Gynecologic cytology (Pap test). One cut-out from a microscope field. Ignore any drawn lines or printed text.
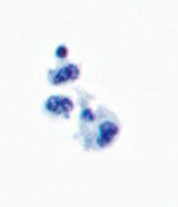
Neutrophil(s).